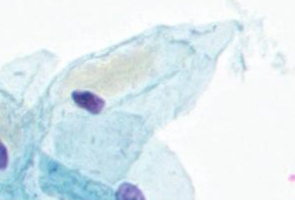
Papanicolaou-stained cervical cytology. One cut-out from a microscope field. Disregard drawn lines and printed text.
The finding here is superficial squamous cell(s).